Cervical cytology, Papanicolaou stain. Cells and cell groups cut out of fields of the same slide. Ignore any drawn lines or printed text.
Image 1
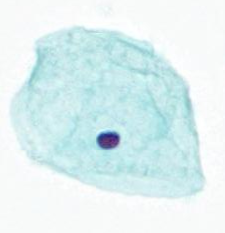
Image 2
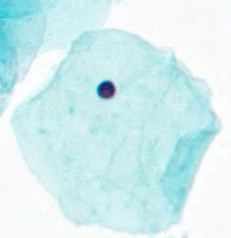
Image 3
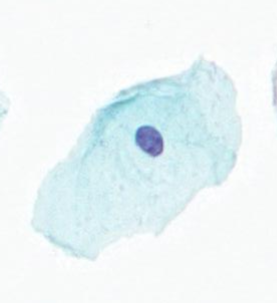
Image 1: superficial squamous cell(s)
Image 2: superficial squamous cell(s)
Image 3: intermediate squamous cell(s)